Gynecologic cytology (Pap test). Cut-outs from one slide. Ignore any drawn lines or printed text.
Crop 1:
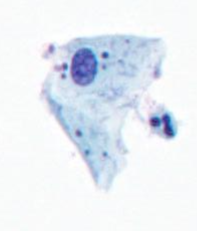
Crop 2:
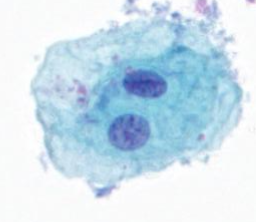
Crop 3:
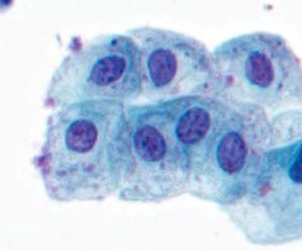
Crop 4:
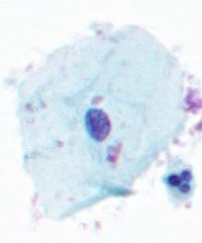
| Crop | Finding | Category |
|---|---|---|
| 1 | intermediate squamous cell(s) | normal cellular component |
| 2 | intermediate squamous cell(s) | normal cellular component |
| 3 | parabasal cell(s) | normal cellular component |
| 4 | intermediate squamous cell(s) | normal cellular component |